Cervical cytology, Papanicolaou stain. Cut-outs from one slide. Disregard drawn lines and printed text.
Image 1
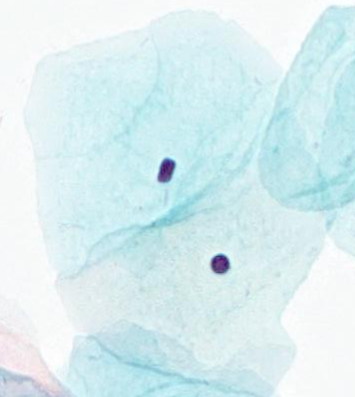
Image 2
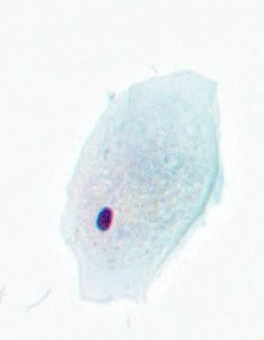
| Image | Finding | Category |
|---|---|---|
| 1 | superficial squamous cell(s) | normal cellular component |
| 2 | superficial squamous cell(s) | normal cellular component |